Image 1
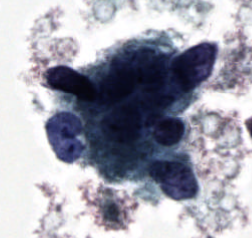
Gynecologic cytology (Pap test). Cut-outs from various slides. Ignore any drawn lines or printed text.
{"finding": "HSIL", "category": "epithelial cell abnormality, squamous"}
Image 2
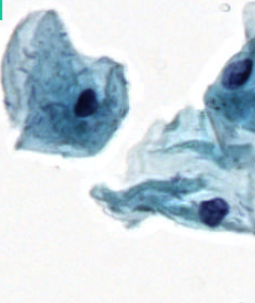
{"finding": "intermediate squamous cell(s)", "category": "normal cellular component"}
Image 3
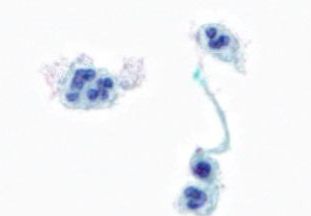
{"finding": "neutrophil(s)"}